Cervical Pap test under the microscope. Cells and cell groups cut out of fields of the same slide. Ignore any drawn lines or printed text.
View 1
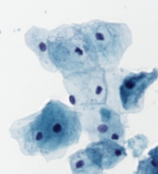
Finding: intermediate squamous cell(s)
Category: normal cellular component
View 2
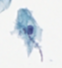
Finding: Candida spp.
Category: organism
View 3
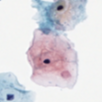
Finding: superficial squamous cell(s)
Category: normal cellular component
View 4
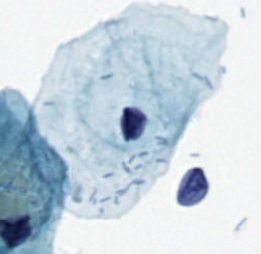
Finding: intermediate squamous cell(s)
Category: normal cellular component
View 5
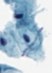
Finding: Candida spp.
Category: organism
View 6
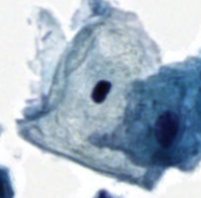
Finding: intermediate squamous cell(s)
Category: normal cellular component
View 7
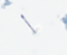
Finding: Candida spp.
Category: organism
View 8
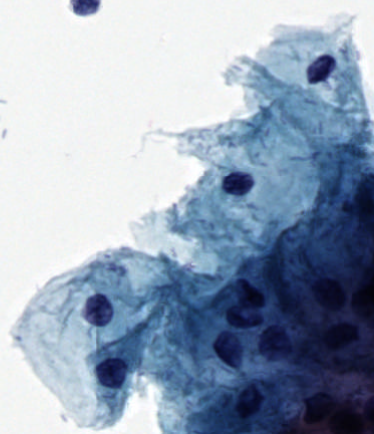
Finding: intermediate squamous cell(s)
Category: normal cellular component